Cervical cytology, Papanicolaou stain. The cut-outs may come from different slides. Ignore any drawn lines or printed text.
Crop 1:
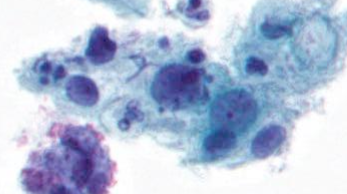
{"finding": "HSIL", "category": "epithelial cell abnormality, squamous"}
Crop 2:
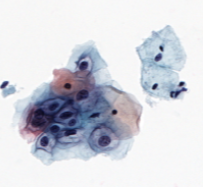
{"finding": "LSIL", "category": "epithelial cell abnormality, squamous"}
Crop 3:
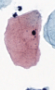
{"finding": "superficial squamous cell(s)", "category": "normal cellular component"}